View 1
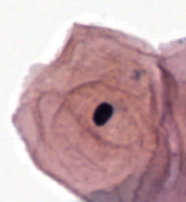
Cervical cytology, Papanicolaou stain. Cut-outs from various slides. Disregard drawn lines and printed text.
This shows superficial squamous cell(s).
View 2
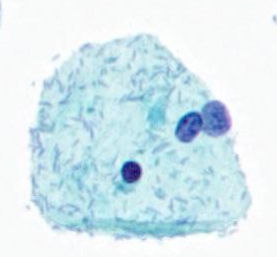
Superficial squamous cell(s).
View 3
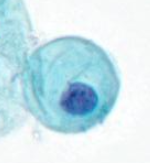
The finding here is squamous metaplasia.
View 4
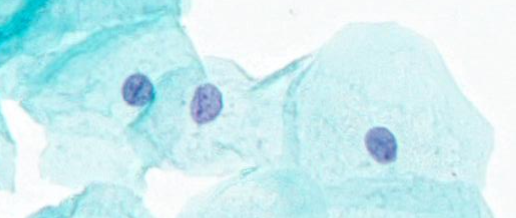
Interpretation: intermediate squamous cell(s).
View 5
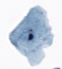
Superficial squamous cell(s).
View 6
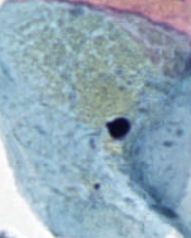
This shows superficial squamous cell(s).